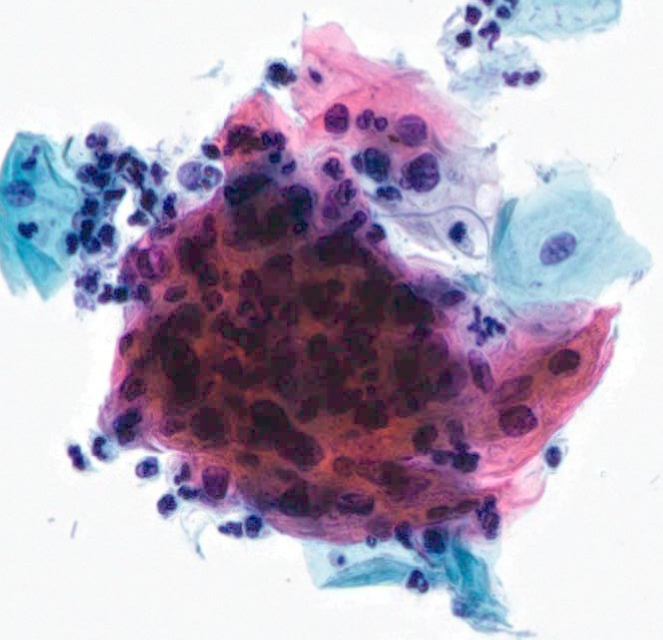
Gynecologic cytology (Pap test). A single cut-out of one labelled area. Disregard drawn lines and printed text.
Seen here: ASC-US (category: epithelial cell abnormality, squamous).